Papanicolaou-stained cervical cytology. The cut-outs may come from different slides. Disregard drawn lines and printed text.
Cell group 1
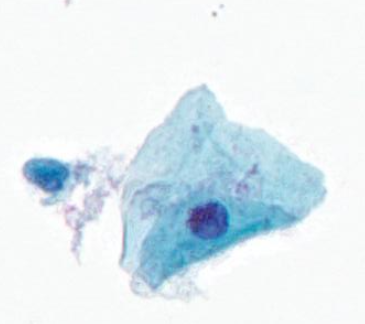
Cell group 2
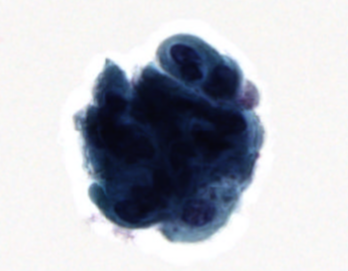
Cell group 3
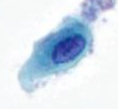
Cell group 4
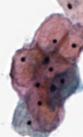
Cell group 1: intermediate squamous cell(s)
Cell group 2: parabasal cell(s)
Cell group 3: squamous metaplasia
Cell group 4: superficial squamous cell(s)